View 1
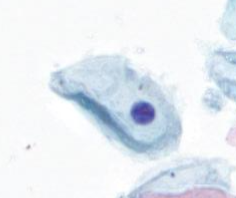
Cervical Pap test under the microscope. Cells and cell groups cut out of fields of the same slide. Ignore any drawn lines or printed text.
Interpretation: intermediate squamous cell(s).
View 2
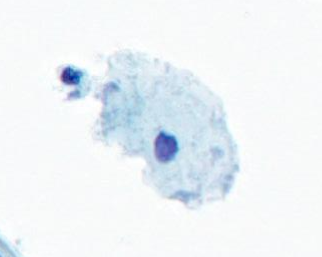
Intermediate squamous cell(s). Category: normal cellular component.
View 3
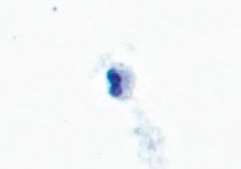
Interpretation: polymorphonuclear neutrophil(s).
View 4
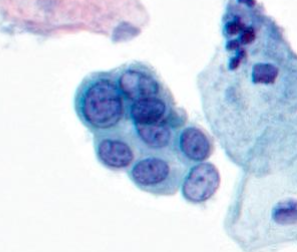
Atypical squamous cells, cannot exclude HSIL (ASC-H).
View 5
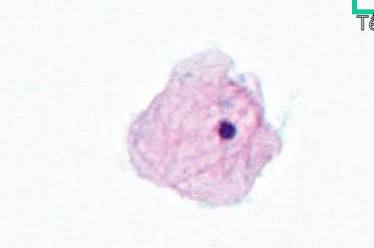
Seen here: superficial squamous cell(s) (category: normal cellular component).
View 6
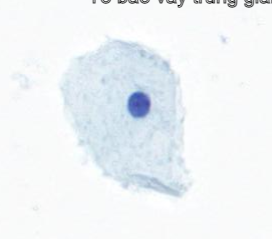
Intermediate squamous cell(s). Category: normal cellular component.
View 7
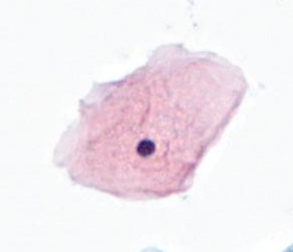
Superficial squamous cell(s). Category: normal cellular component.
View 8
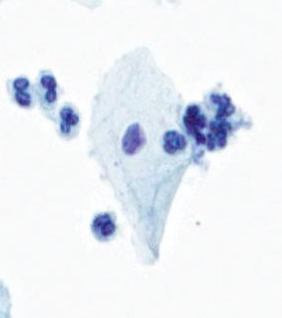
Interpretation: intermediate squamous cell(s).